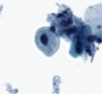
Gynecologic cytology (Pap test).
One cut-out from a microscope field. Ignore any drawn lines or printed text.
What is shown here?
Read as intermediate squamous cell(s).